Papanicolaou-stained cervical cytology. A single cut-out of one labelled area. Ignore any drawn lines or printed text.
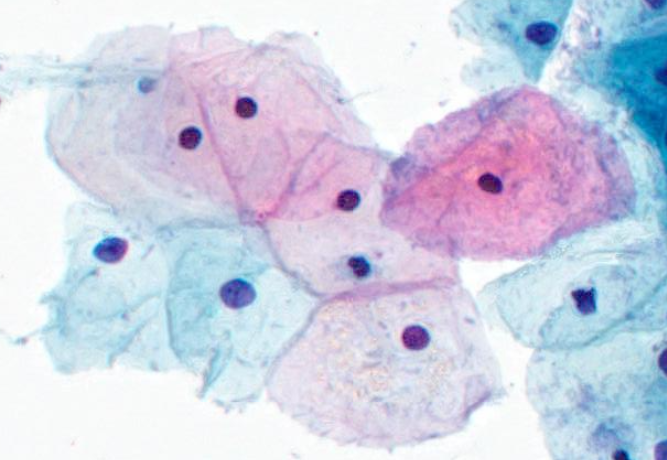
This shows superficial squamous cell(s).